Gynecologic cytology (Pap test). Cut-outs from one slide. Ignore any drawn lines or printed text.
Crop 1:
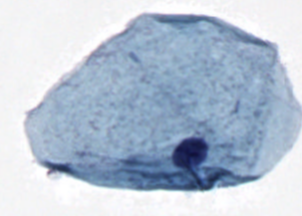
Intermediate squamous cell(s). Category: normal cellular component.
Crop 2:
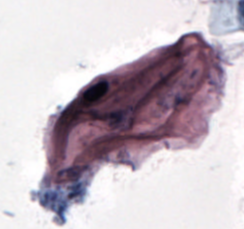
Superficial squamous cell(s).
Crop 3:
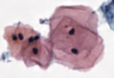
Read as superficial squamous cell(s).
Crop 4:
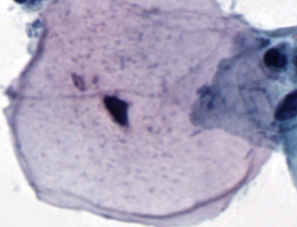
Read as superficial squamous cell(s).
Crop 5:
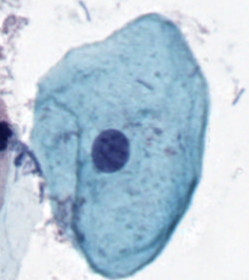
The finding here is intermediate squamous cell(s).